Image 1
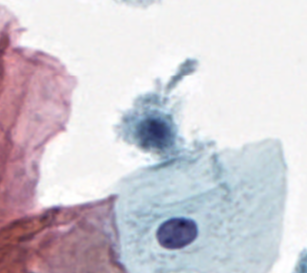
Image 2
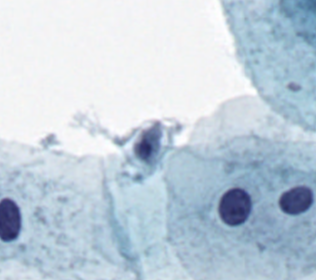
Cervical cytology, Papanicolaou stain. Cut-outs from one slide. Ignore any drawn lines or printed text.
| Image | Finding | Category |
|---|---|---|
| 1 | Trichomonas vaginalis | organism |
| 2 | Trichomonas vaginalis | organism |